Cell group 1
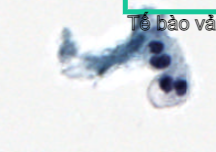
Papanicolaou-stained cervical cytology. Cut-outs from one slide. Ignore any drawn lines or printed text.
This shows polymorphonuclear neutrophil(s).
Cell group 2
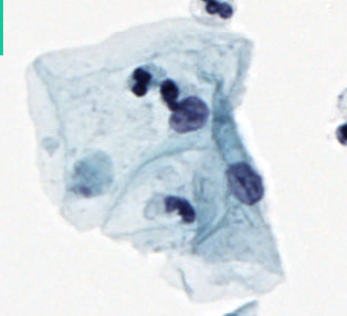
Interpretation: intermediate squamous cell(s).
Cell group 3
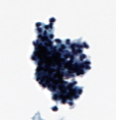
This shows polymorphonuclear neutrophil(s).
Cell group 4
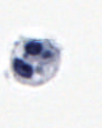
This shows polymorphonuclear neutrophil(s).
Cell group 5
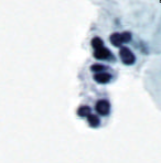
Interpretation: polymorphonuclear neutrophil(s).
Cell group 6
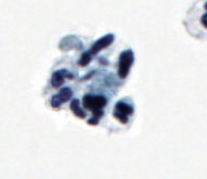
Read as polymorphonuclear neutrophil(s).